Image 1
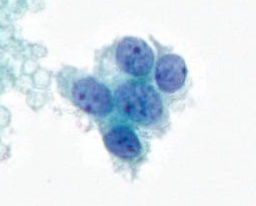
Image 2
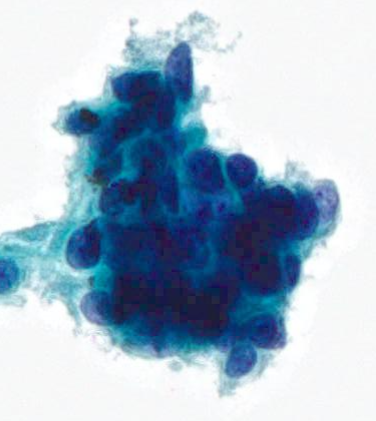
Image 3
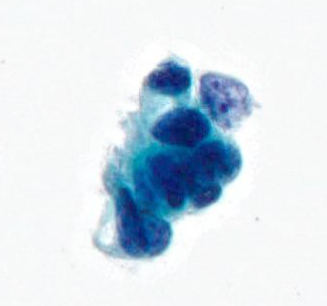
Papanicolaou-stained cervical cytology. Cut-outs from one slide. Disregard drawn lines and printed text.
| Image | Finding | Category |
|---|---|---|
| 1 | HSIL | epithelial cell abnormality, squamous |
| 2 | atypical squamous cells, cannot exclude HSIL (ASC-H) | epithelial cell abnormality, squamous |
| 3 | HSIL | epithelial cell abnormality, squamous |